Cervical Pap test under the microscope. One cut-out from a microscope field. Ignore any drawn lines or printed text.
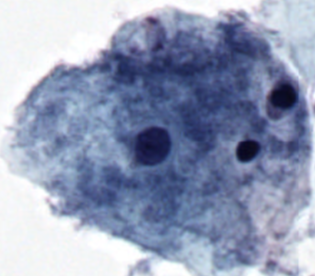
{"finding": "Gardnerella vaginalis", "category": "organism"}